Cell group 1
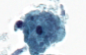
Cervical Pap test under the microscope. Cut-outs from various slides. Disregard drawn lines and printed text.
Gardnerella vaginalis (shift in flora suggestive of bacterial vaginosis).
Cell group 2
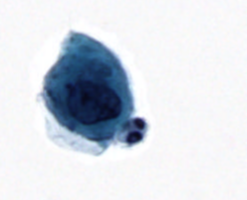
This shows atypical squamous cells, cannot exclude HSIL (ASC-H).
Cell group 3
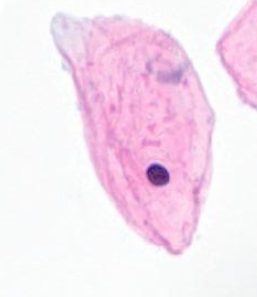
Read as superficial squamous cell(s).
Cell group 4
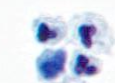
Interpretation: polymorphonuclear neutrophil(s).